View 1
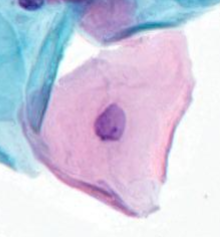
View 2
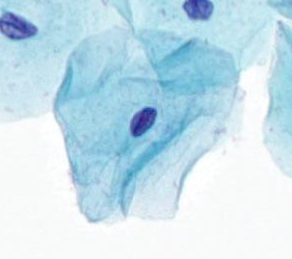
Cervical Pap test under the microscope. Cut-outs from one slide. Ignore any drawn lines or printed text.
View 1: intermediate squamous cell(s)
View 2: intermediate squamous cell(s)